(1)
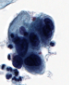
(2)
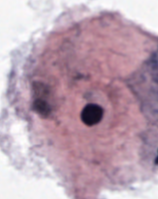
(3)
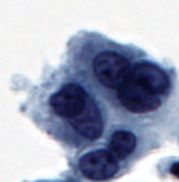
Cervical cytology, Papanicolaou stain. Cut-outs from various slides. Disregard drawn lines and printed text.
Image 1: high-grade squamous intraepithelial lesion (HSIL)
Image 2: superficial squamous cell(s)
Image 3: high-grade squamous intraepithelial lesion (HSIL)